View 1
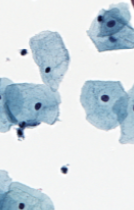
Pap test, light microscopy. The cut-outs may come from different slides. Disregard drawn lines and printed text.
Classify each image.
Intermediate squamous cell(s).
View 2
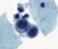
This shows atypical squamous cells, cannot exclude HSIL (ASC-H).
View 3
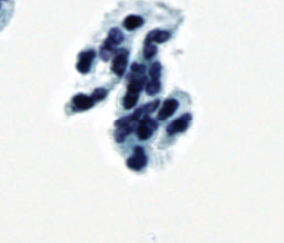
Read as neutrophil(s).
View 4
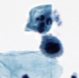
Atypical squamous cells, cannot exclude HSIL (ASC-H).
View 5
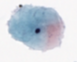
Seen here: superficial squamous cell(s) (category: normal cellular component).
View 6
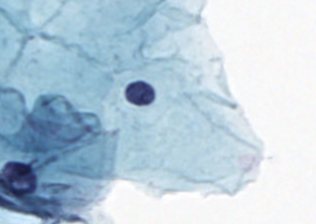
Read as intermediate squamous cell(s).
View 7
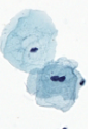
Intermediate squamous cell(s).
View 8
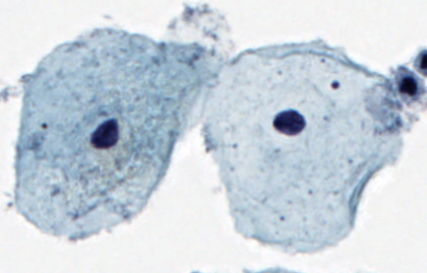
The finding here is superficial squamous cell(s).